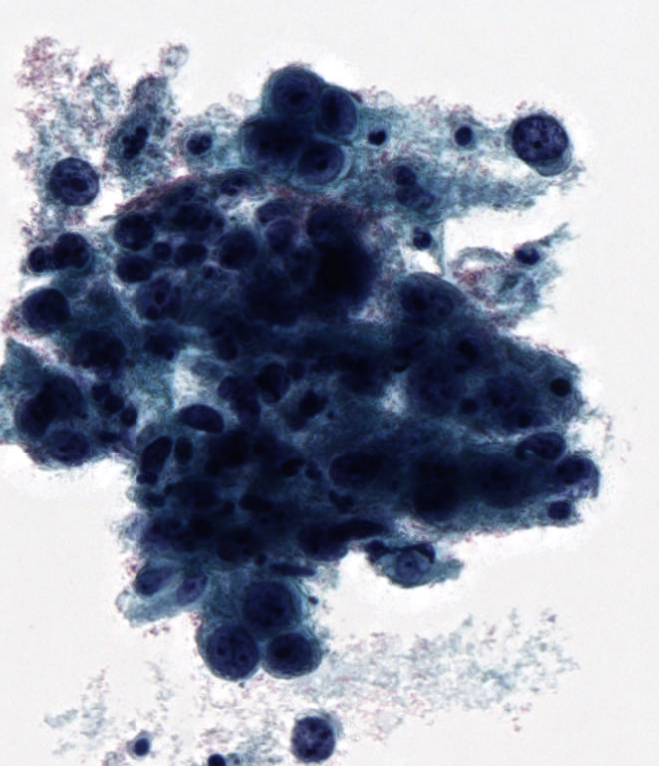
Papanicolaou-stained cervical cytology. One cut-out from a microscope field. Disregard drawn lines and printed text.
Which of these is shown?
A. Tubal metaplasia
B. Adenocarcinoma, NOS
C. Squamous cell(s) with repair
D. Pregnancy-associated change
B. Adenocarcinoma, NOS